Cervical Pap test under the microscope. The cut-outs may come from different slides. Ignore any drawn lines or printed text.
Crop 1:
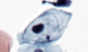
Seen here: atypical squamous cells of undetermined significance (ASC-US) (category: epithelial cell abnormality, squamous).
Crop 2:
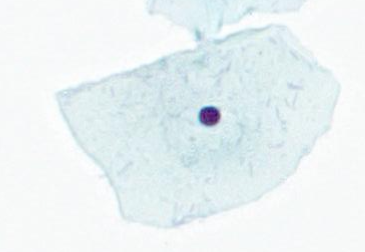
Superficial squamous cell(s).
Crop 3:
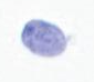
Interpretation: lymphocyte(s).
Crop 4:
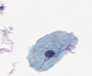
Interpretation: intermediate squamous cell(s).